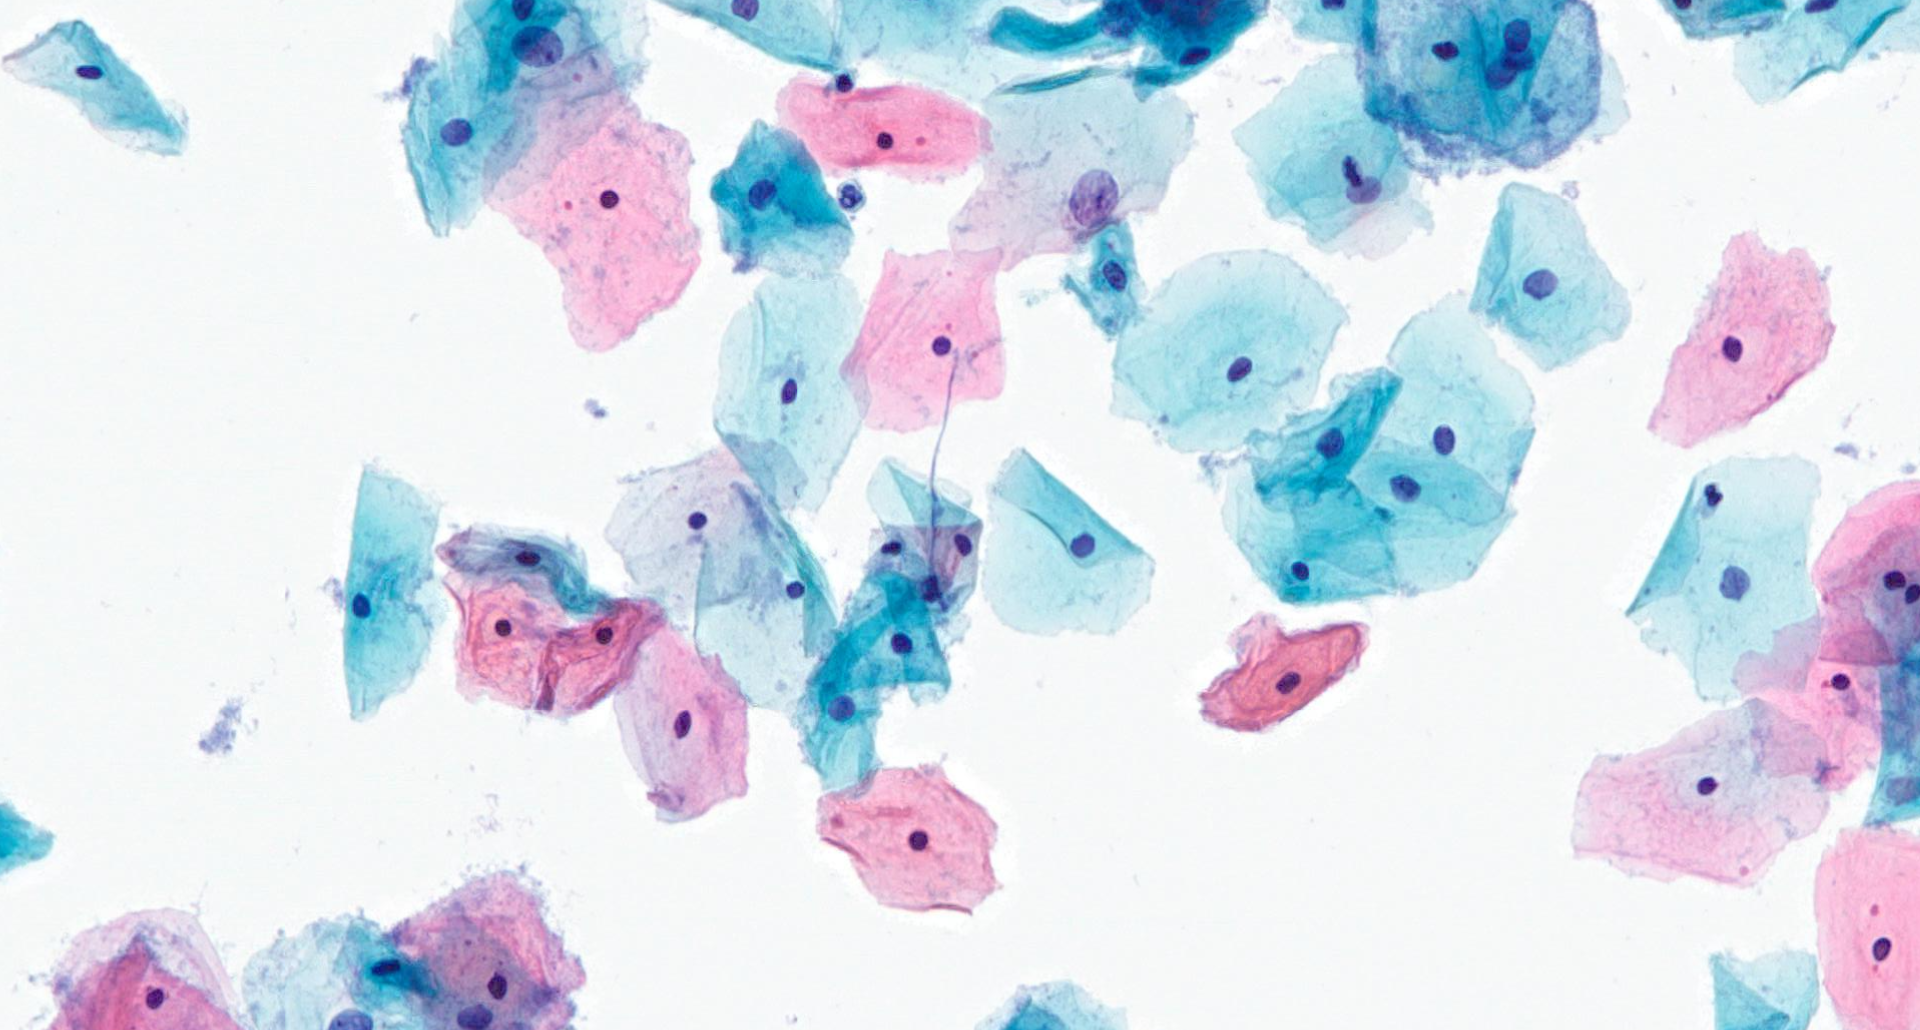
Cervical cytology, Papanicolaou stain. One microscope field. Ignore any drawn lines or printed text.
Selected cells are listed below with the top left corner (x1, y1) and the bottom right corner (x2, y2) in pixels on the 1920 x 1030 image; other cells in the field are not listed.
- x1=320, y1=435, x2=451, y2=726: superficial squamous cell(s)
- x1=433, y1=437, x2=857, y2=825: superficial squamous cell(s)
- x1=469, y1=69, x2=717, y2=360: superficial squamous cell(s)
- x1=785, y1=753, x2=1029, y2=963: superficial squamous cell(s)
- x1=945, y1=45, x2=1209, y2=275: ASC-US
- x1=956, y1=437, x2=1150, y2=661: intermediate squamous cell(s)
- x1=1196, y1=437, x2=1403, y2=771: superficial squamous cell(s)
- x1=1451, y1=166, x2=1660, y2=388: intermediate squamous cell(s)
- x1=1622, y1=451, x2=1832, y2=715: intermediate squamous cell(s)
- x1=1629, y1=196, x2=1843, y2=448: superficial squamous cell(s)